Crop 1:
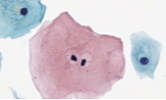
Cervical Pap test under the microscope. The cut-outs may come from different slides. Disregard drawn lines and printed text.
Interpretation: superficial squamous cell(s).
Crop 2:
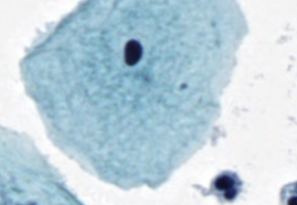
Superficial squamous cell(s). Category: normal cellular component.
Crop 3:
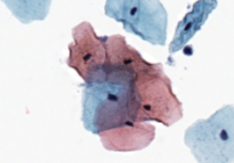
Superficial squamous cell(s).
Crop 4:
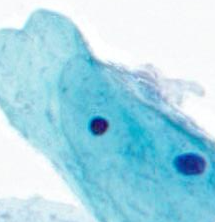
Interpretation: superficial squamous cell(s).
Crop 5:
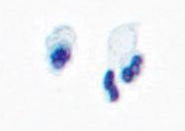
This shows neutrophil(s).